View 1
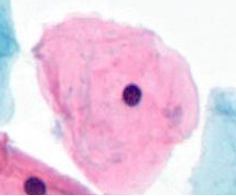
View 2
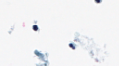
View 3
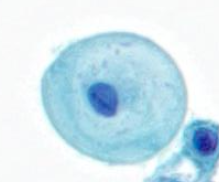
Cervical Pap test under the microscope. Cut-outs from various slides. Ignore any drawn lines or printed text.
View 1: superficial squamous cell(s)
View 2: polymorphonuclear neutrophil(s)
View 3: parabasal cell(s)